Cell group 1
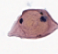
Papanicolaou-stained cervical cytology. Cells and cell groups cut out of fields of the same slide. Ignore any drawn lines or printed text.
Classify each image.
Superficial squamous cell(s).
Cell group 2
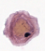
Interpretation: superficial squamous cell(s).
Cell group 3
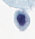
The finding here is high-grade squamous intraepithelial lesion (HSIL).